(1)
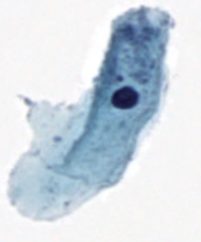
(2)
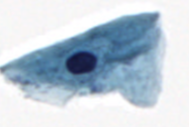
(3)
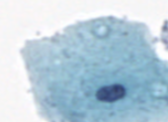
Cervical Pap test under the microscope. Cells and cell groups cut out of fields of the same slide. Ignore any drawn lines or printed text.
Image 1: superficial squamous cell(s)
Image 2: superficial squamous cell(s)
Image 3: superficial squamous cell(s)